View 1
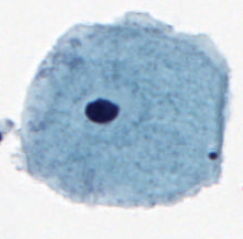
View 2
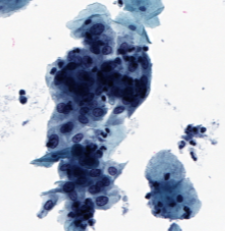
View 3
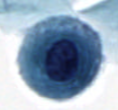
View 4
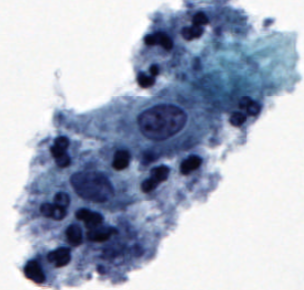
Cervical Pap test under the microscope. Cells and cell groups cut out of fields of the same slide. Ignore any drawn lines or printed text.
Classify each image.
View 1: intermediate squamous cell(s)
View 2: squamous cell(s) with repair
View 3: parabasal cell(s)
View 4: squamous cell(s) with repair